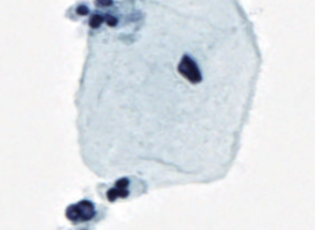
Papanicolaou-stained cervical cytology.
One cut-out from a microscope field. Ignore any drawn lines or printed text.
Finding: superficial squamous cell(s)
Category: normal cellular component